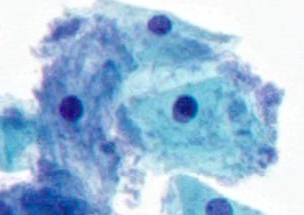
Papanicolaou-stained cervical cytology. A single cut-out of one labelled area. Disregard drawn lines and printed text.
Seen here: Gardnerella vaginalis (category: organism).